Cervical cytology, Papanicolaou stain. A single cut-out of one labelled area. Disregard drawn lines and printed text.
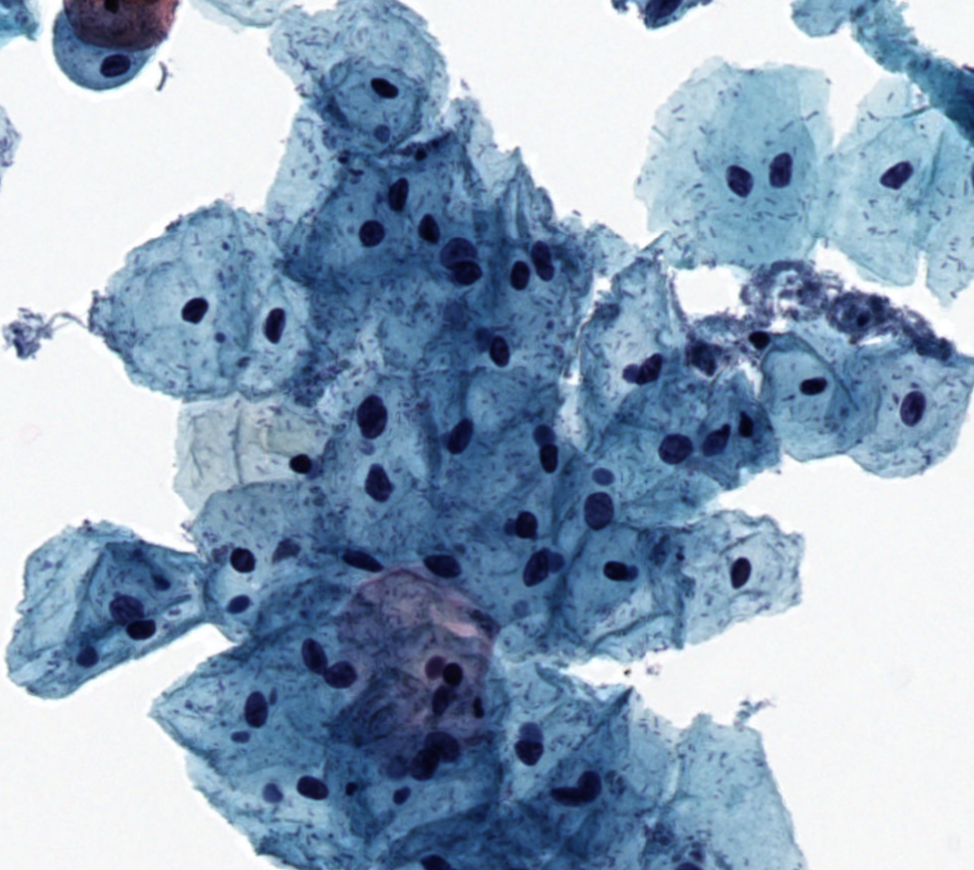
Finding: intermediate squamous cell(s)
Category: normal cellular component